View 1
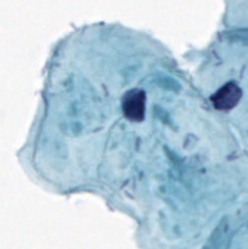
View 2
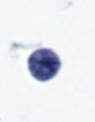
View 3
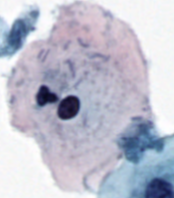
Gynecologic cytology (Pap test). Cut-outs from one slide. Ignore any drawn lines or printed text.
View 1: intermediate squamous cell(s)
View 2: lymphocyte(s)
View 3: superficial squamous cell(s)